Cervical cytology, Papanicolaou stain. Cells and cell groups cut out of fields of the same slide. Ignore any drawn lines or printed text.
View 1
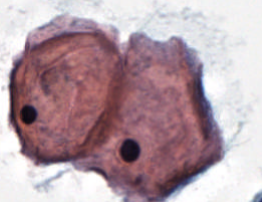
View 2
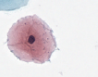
View 1: superficial squamous cell(s)
View 2: superficial squamous cell(s)